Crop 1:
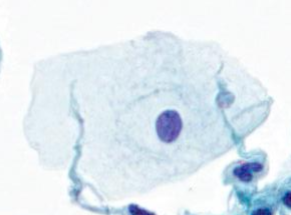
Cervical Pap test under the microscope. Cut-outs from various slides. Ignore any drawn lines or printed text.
Finding: intermediate squamous cell(s)
Category: normal cellular component
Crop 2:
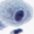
Finding: atypical squamous cells of undetermined significance (ASC-US)
Category: epithelial cell abnormality, squamous
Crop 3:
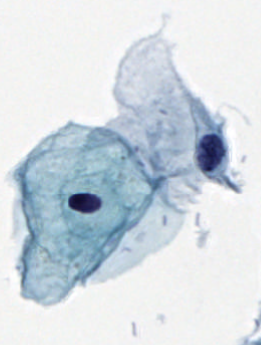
Finding: intermediate squamous cell(s)
Category: normal cellular component
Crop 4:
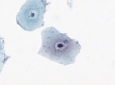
Finding: squamous cell(s) with a perinuclear halo